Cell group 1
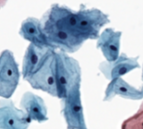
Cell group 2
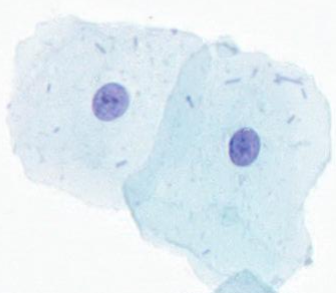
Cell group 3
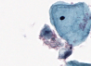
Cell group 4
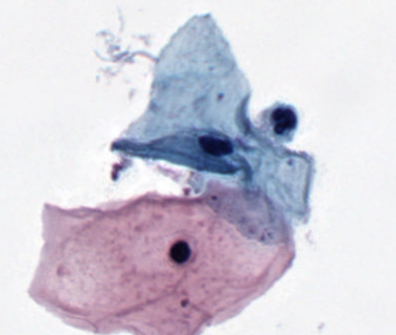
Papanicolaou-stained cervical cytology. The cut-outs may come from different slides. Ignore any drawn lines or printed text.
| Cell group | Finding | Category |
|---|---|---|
| 1 | intermediate squamous cell(s) | normal cellular component |
| 2 | intermediate squamous cell(s) | normal cellular component |
| 3 | Trichomonas vaginalis | organism |
| 4 | superficial squamous cell(s) | normal cellular component |